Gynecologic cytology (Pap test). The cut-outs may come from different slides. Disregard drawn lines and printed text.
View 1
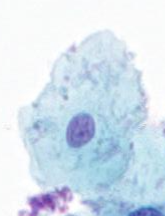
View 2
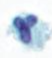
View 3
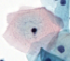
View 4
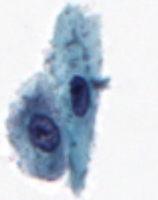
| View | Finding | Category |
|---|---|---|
| 1 | intermediate squamous cell(s) | normal cellular component |
| 2 | neutrophil(s) | - |
| 3 | superficial squamous cell(s) | normal cellular component |
| 4 | intermediate squamous cell(s) | normal cellular component |